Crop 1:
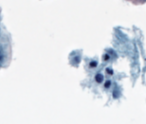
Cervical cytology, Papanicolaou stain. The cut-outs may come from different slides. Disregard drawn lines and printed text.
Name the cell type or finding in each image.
This shows Trichomonas vaginalis.
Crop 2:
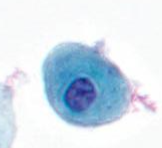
Interpretation: ASC-H.
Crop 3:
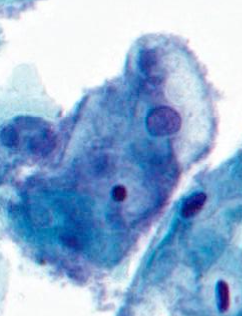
Seen here: shift in flora suggestive of bacterial vaginosis (category: organism).